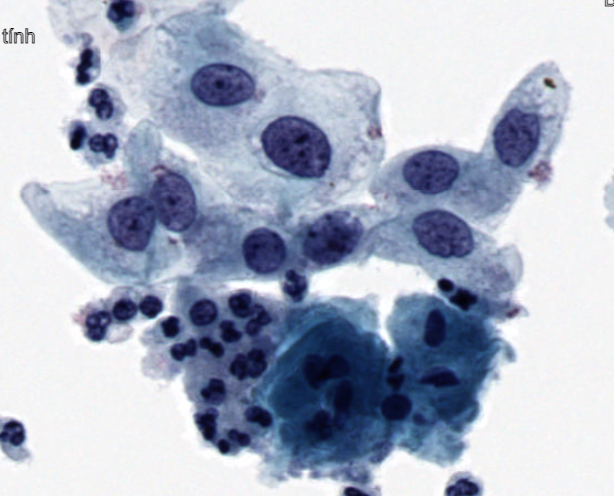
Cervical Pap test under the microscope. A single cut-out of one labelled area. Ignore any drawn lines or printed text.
Seen here: low-grade squamous intraepithelial lesion (LSIL) (category: epithelial cell abnormality, squamous).